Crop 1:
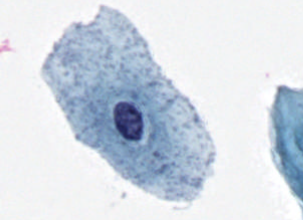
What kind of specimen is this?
Pap test, light microscopy.
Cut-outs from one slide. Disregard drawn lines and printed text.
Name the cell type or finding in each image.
This shows intermediate squamous cell(s).
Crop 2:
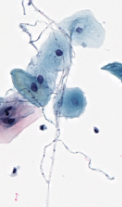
Seen here: Candida spp. (category: organism).
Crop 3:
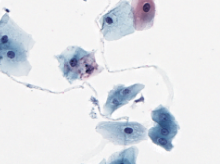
Read as Candida spp.
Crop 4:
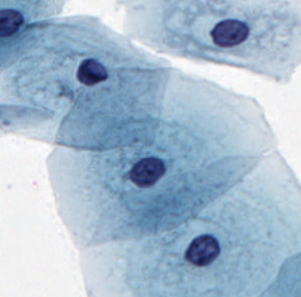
This shows intermediate squamous cell(s).
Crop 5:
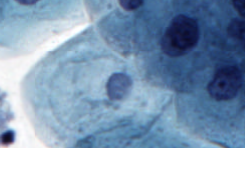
Interpretation: intermediate squamous cell(s).